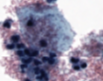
Cervical cytology, Papanicolaou stain.
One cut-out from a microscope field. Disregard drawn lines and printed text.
Finding: Gardnerella vaginalis
Category: organism